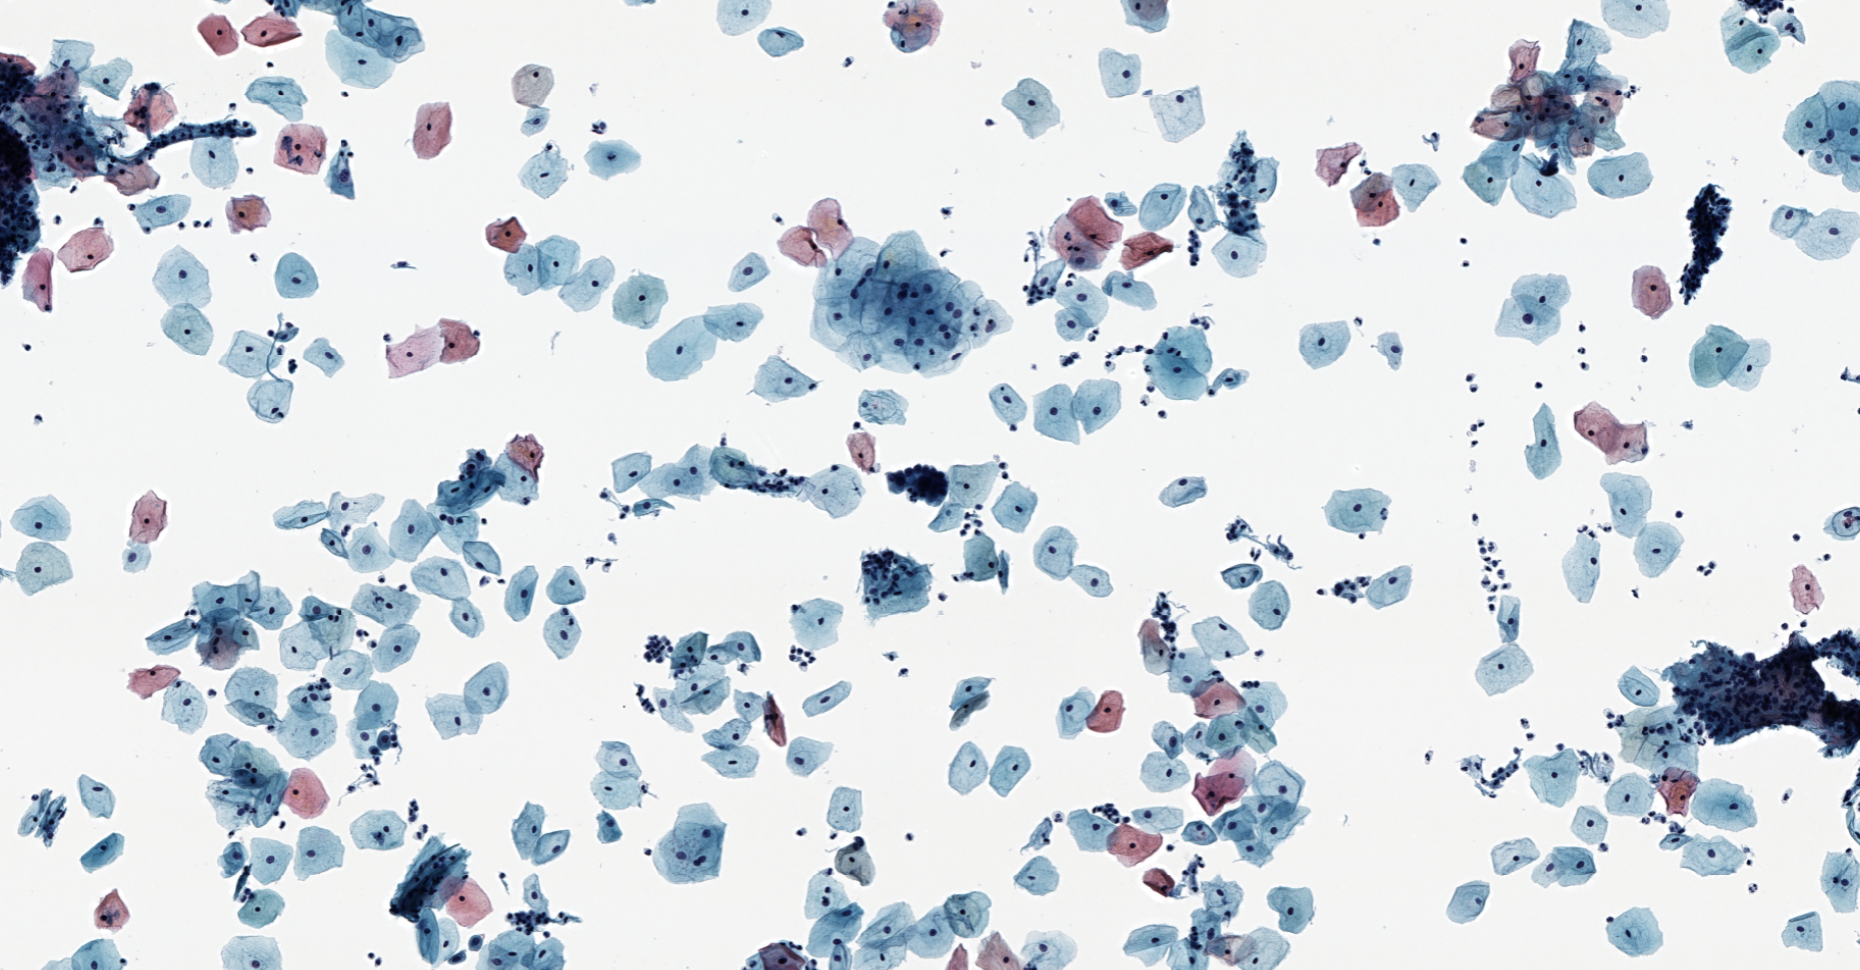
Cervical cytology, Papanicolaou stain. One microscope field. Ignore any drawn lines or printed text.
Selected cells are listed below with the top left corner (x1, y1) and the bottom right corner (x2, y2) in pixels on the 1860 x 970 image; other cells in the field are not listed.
- x1=366, y1=306, x2=506, y2=391: superficial squamous cell(s)
- x1=560, y1=251, x2=780, y2=384: intermediate squamous cell(s)
- x1=796, y1=241, x2=1029, y2=399: intermediate squamous cell(s)
- x1=860, y1=451, x2=967, y2=520: endocervical cell(s)
- x1=1010, y1=360, x2=1138, y2=446: intermediate squamous cell(s)
- x1=1278, y1=309, x2=1384, y2=377: intermediate squamous cell(s)